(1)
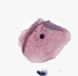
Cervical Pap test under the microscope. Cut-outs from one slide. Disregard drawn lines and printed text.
Read as superficial squamous cell(s).
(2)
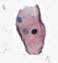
This shows superficial squamous cell(s).
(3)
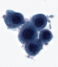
Seen here: parabasal cell(s) (category: normal cellular component).